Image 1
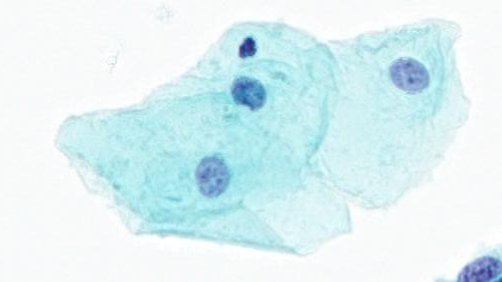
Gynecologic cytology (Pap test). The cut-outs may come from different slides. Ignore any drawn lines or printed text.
{"finding": "intermediate squamous cell(s)", "category": "normal cellular component"}
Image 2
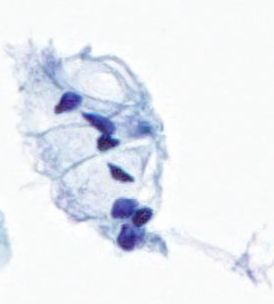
{"finding": "endocervical cell(s)", "category": "normal cellular component"}
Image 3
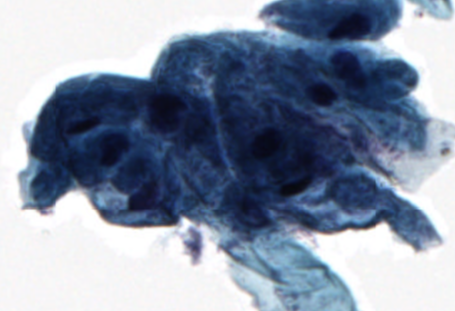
{"finding": "squamous metaplasia", "category": "non-neoplastic finding"}
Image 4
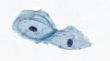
{"finding": "superficial squamous cell(s)", "category": "normal cellular component"}
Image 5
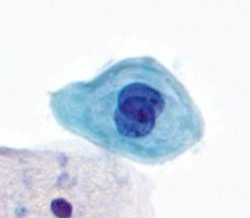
{"finding": "LSIL", "category": "epithelial cell abnormality, squamous"}